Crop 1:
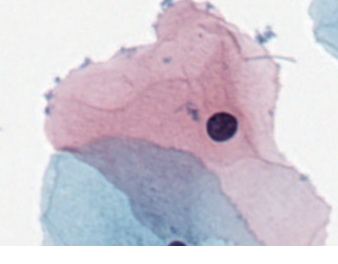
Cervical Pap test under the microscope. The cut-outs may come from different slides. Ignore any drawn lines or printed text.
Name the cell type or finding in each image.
This shows superficial squamous cell(s).
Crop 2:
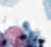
Read as Trichomonas vaginalis.
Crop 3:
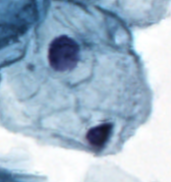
The finding here is intermediate squamous cell(s).
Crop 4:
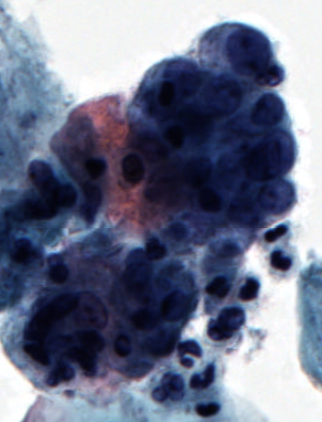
Seen here: squamous cell(s) with repair (category: non-neoplastic finding).
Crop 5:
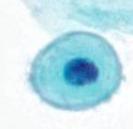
Read as squamous metaplasia.
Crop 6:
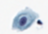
ASC-US.